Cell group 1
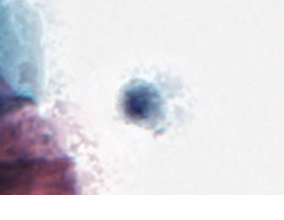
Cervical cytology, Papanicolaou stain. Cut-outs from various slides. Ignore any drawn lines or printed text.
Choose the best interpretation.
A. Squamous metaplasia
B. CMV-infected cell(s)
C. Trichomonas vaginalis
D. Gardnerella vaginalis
C. Trichomonas vaginalis
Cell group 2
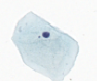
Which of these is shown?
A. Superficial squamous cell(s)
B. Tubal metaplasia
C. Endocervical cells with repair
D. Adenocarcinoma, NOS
A. Superficial squamous cell(s)